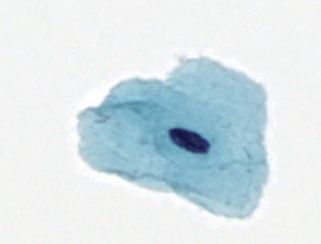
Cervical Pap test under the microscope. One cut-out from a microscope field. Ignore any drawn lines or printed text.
Finding: superficial squamous cell(s)
Category: normal cellular component